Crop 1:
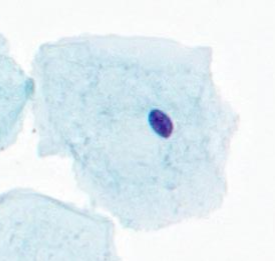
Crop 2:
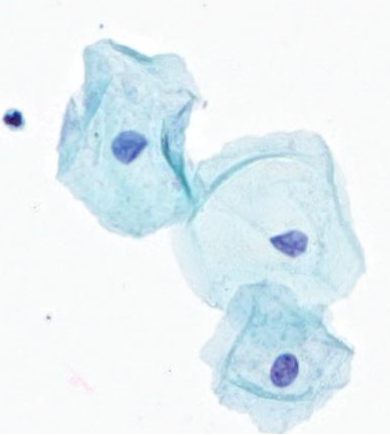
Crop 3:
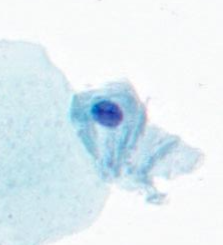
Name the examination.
Papanicolaou-stained cervical cytology.
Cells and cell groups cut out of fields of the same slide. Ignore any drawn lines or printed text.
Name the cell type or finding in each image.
Crop 1: intermediate squamous cell(s)
Crop 2: intermediate squamous cell(s)
Crop 3: intermediate squamous cell(s)